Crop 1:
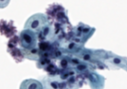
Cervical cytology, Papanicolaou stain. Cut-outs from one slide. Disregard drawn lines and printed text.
Seen here: ASC-H (category: epithelial cell abnormality, squamous).
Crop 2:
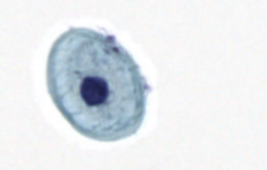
Parabasal cell(s). Category: normal cellular component.
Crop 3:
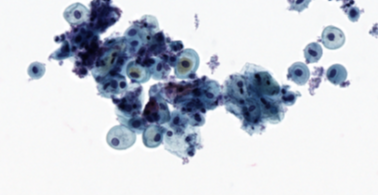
Parabasal cell(s). Category: normal cellular component.
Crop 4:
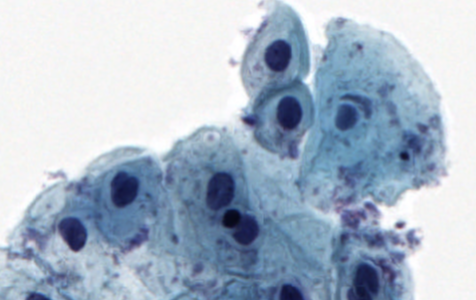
This shows parabasal cell(s).
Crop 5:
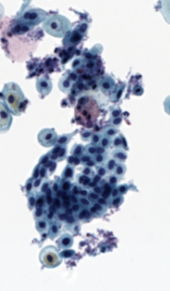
Read as ASC-H.